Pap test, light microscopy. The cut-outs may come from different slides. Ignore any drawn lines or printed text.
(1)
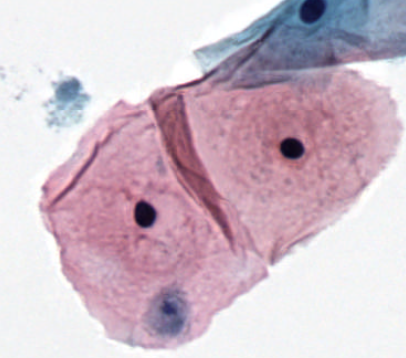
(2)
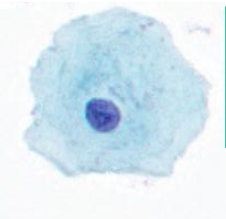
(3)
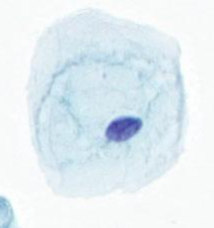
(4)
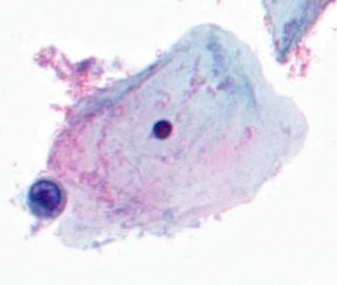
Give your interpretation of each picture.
Image 1: superficial squamous cell(s)
Image 2: intermediate squamous cell(s)
Image 3: intermediate squamous cell(s)
Image 4: superficial squamous cell(s)